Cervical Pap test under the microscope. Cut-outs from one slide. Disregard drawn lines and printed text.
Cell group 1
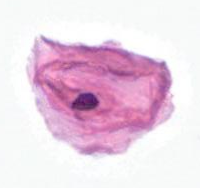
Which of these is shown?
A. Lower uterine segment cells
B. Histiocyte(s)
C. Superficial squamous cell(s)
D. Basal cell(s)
C. Superficial squamous cell(s)
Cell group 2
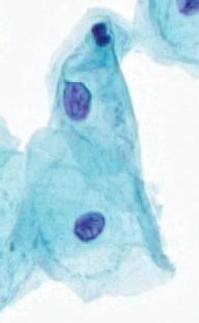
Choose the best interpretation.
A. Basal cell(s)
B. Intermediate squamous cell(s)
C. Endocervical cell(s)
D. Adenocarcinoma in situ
B. Intermediate squamous cell(s)
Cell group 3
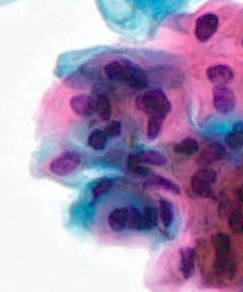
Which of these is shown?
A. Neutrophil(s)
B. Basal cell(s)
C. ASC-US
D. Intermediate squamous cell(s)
C. ASC-US